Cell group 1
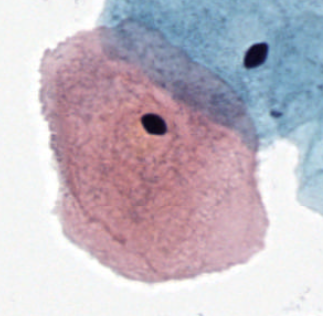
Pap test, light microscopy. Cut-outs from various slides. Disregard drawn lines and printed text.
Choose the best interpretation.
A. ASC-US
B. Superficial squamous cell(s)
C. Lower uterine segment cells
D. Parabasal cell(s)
B. Superficial squamous cell(s)
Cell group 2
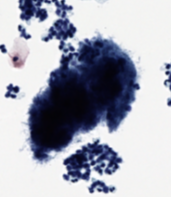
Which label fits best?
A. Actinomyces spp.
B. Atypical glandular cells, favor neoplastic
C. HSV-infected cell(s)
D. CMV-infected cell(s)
A. Actinomyces spp.
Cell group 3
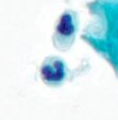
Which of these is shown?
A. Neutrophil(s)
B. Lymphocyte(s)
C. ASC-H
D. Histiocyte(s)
A. Neutrophil(s)